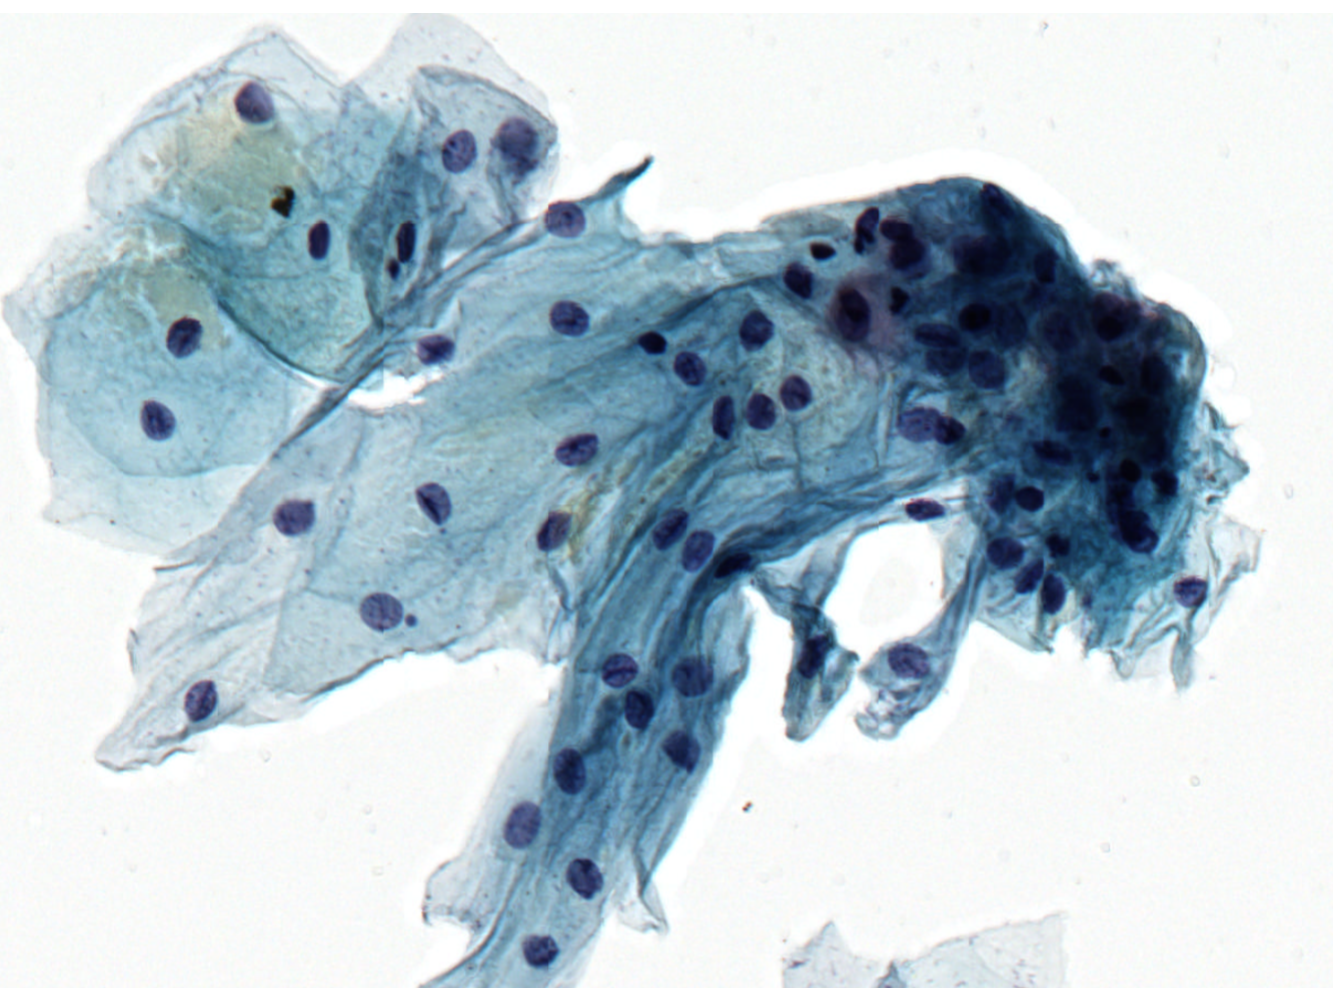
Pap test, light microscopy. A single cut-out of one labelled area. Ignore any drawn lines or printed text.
Intermediate squamous cell(s).